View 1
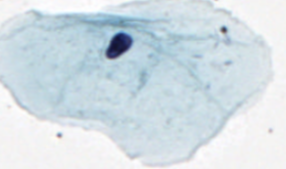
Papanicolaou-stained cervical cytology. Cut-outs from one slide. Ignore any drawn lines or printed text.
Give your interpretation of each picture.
Read as superficial squamous cell(s).
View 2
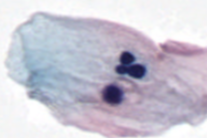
Superficial squamous cell(s). Category: normal cellular component.
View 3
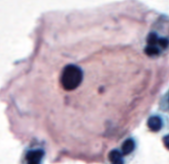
This shows superficial squamous cell(s).
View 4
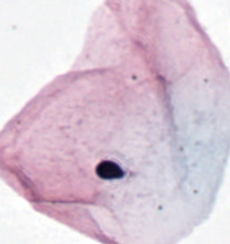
Interpretation: superficial squamous cell(s).
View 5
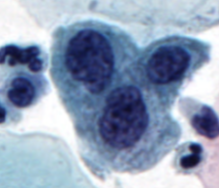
The finding here is atypical squamous cells, cannot exclude HSIL (ASC-H).